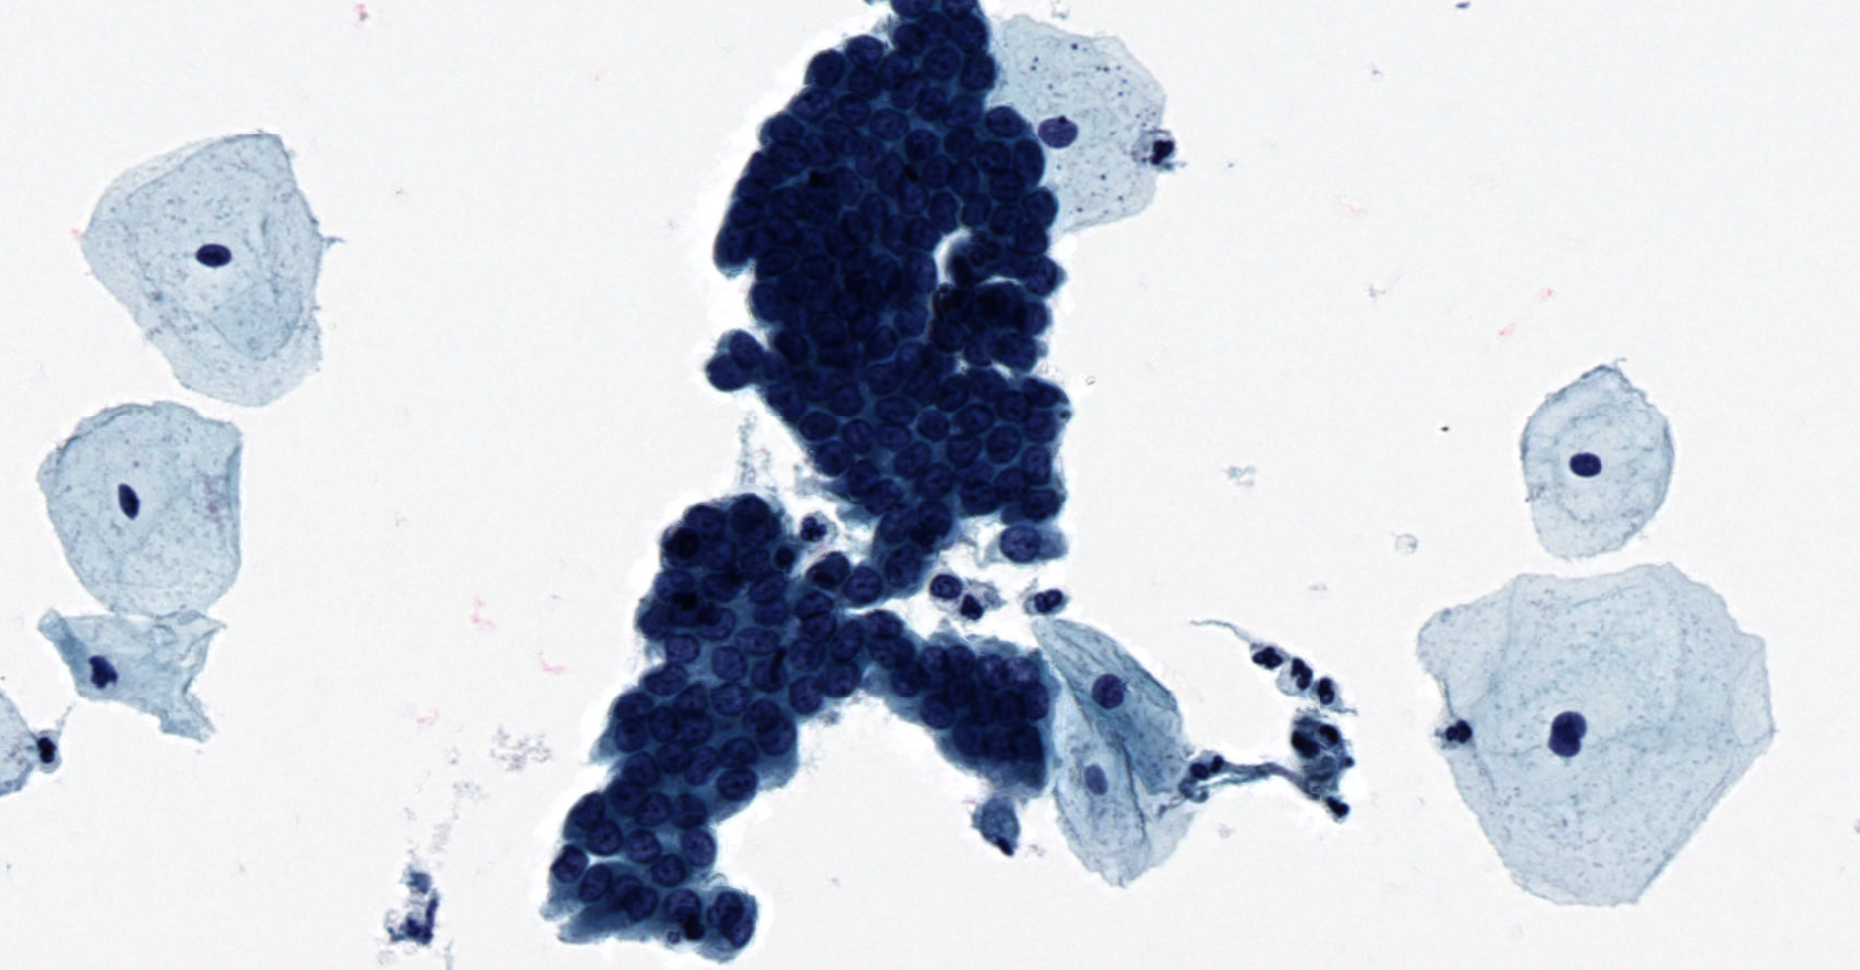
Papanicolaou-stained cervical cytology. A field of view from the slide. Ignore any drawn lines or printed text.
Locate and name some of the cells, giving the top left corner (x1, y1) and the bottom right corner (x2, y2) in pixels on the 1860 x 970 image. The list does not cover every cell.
1. Superficial squamous cell(s): x1=15, y1=128, x2=371, y2=790
2. Endocervical glandular cell(s): x1=472, y1=0, x2=1261, y2=963
3. Intermediate squamous cell(s): x1=1425, y1=294, x2=1860, y2=925